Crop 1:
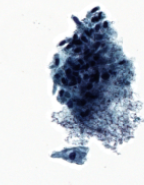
Gynecologic cytology (Pap test).
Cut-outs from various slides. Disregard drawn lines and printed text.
Read as atypical glandular cells, not otherwise specified (AGC-NOS).
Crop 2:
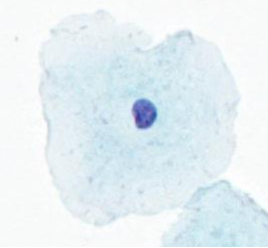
Intermediate squamous cell(s).
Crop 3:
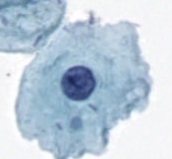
Interpretation: intermediate squamous cell(s).
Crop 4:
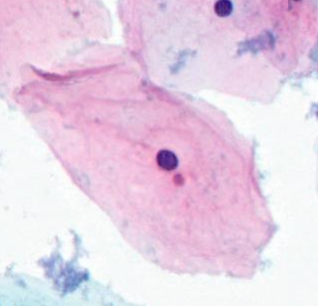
Seen here: superficial squamous cell(s) (category: normal cellular component).
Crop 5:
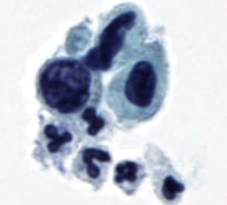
This shows HSIL.
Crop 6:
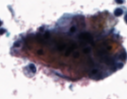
Shift in flora suggestive of bacterial vaginosis.